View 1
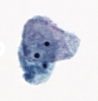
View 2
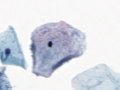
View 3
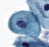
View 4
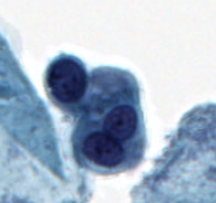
Gynecologic cytology (Pap test).
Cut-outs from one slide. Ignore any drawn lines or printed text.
{"view_1": "Gardnerella vaginalis", "view_2": "Gardnerella vaginalis", "view_3": "squamous metaplasia", "view_4": "squamous metaplasia"}